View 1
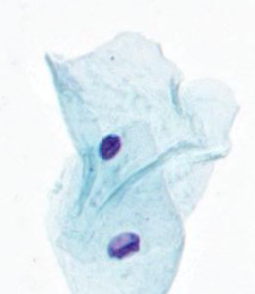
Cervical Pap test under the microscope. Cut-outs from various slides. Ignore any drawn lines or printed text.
Finding: superficial squamous cell(s)
Category: normal cellular component
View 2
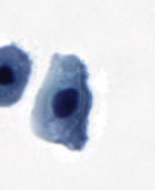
Finding: parabasal cell(s)
Category: normal cellular component
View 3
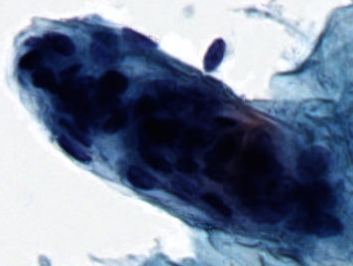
Finding: squamous metaplasia
Category: non-neoplastic finding